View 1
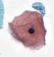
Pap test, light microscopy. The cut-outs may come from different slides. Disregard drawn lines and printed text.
Finding: superficial squamous cell(s)
Category: normal cellular component
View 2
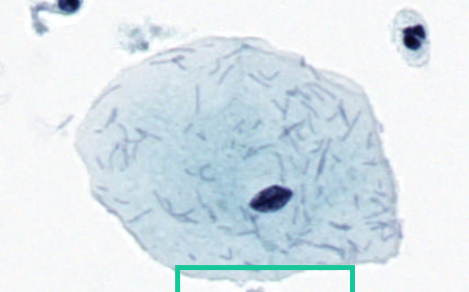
Finding: intermediate squamous cell(s)
Category: normal cellular component
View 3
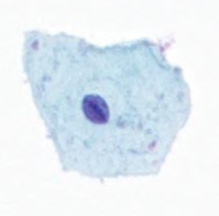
Finding: intermediate squamous cell(s)
Category: normal cellular component